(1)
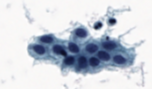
Cervical Pap test under the microscope.
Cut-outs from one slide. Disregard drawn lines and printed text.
{"finding": "parabasal cell(s)", "category": "normal cellular component"}
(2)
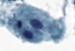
{"finding": "intermediate squamous cell(s)", "category": "normal cellular component"}
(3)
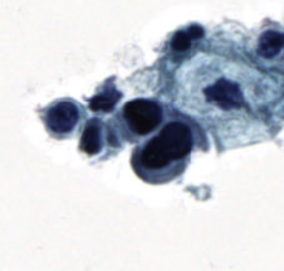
{"finding": "HSIL", "category": "epithelial cell abnormality, squamous"}
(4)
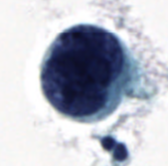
{"finding": "HSIL", "category": "epithelial cell abnormality, squamous"}